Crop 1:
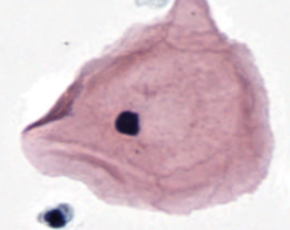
Cervical cytology, Papanicolaou stain.
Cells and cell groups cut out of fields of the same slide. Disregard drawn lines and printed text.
Finding: superficial squamous cell(s)
Category: normal cellular component
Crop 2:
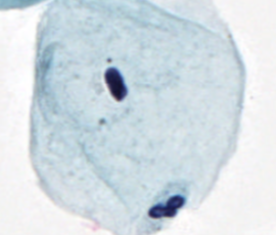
Finding: superficial squamous cell(s)
Category: normal cellular component
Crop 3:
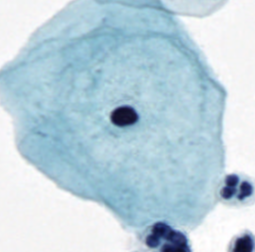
Finding: superficial squamous cell(s)
Category: normal cellular component
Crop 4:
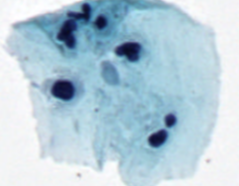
Finding: superficial squamous cell(s)
Category: normal cellular component
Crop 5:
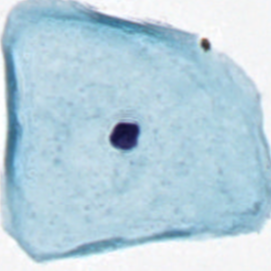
Finding: superficial squamous cell(s)
Category: normal cellular component